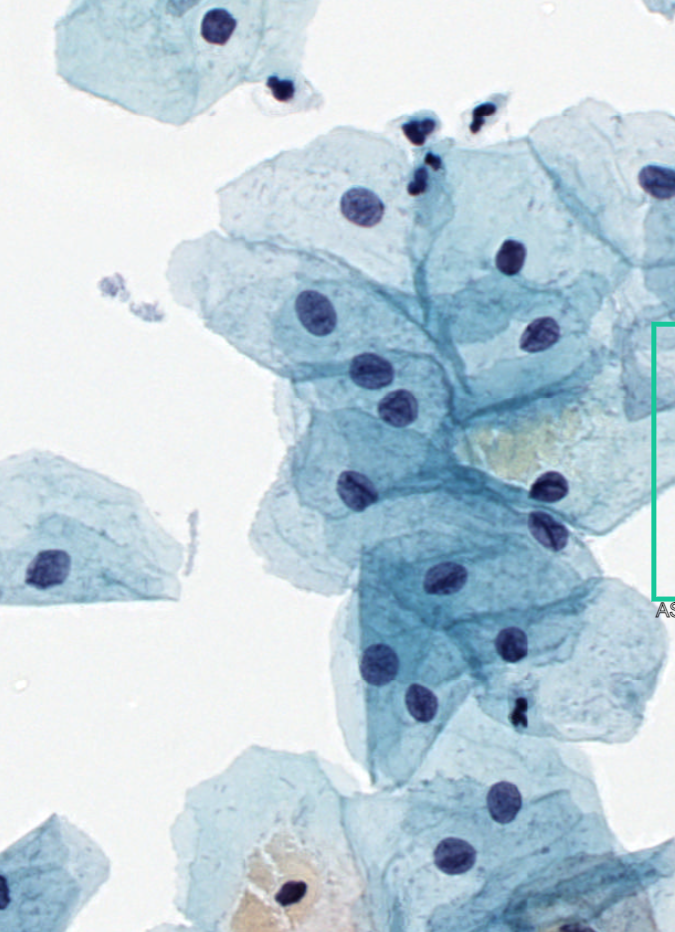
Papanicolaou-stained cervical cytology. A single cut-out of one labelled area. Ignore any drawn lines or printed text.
Finding: intermediate squamous cell(s)
Category: normal cellular component